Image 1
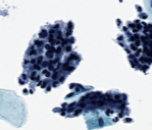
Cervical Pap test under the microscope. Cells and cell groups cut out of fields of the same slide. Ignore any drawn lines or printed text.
Polymorphonuclear neutrophil(s).
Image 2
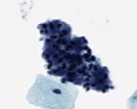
Interpretation: polymorphonuclear neutrophil(s).
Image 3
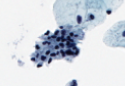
Polymorphonuclear neutrophil(s).
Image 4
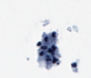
Polymorphonuclear neutrophil(s).